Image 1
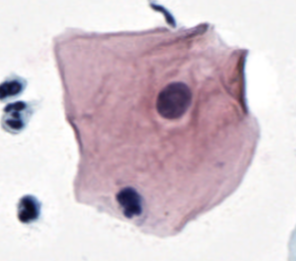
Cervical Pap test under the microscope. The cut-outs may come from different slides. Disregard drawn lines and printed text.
Finding: intermediate squamous cell(s)
Category: normal cellular component
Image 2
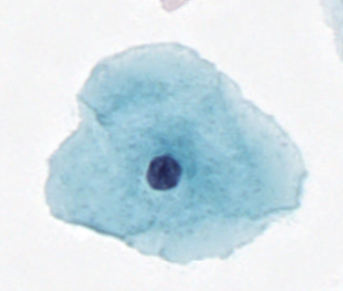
Finding: intermediate squamous cell(s)
Category: normal cellular component
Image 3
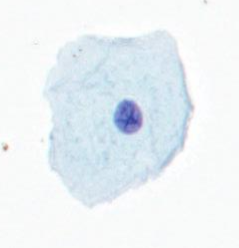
Finding: intermediate squamous cell(s)
Category: normal cellular component
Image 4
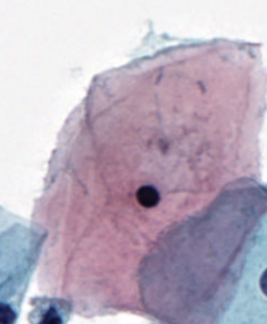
Finding: superficial squamous cell(s)
Category: normal cellular component
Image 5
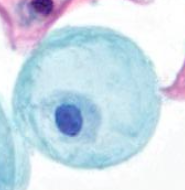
Finding: intermediate squamous cell(s)
Category: normal cellular component